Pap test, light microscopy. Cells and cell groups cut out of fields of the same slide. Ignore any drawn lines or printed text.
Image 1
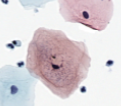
This shows superficial squamous cell(s).
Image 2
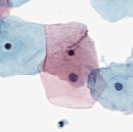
Interpretation: superficial squamous cell(s).
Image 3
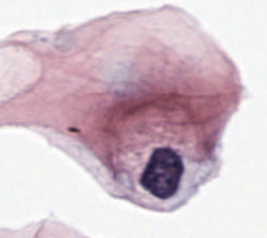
ASC-US.
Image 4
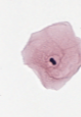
This shows superficial squamous cell(s).